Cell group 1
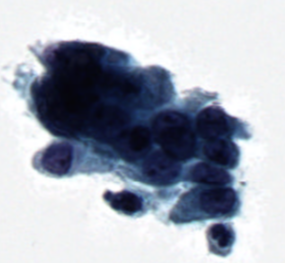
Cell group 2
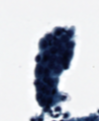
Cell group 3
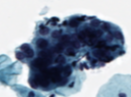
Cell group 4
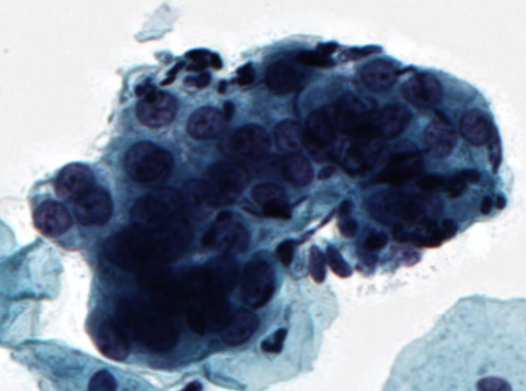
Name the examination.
Papanicolaou-stained cervical cytology.
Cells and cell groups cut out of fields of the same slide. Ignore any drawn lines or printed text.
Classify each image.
Cell group 1: endometrial cells
Cell group 2: endometrial cells
Cell group 3: endometrial cells
Cell group 4: endometrial cells